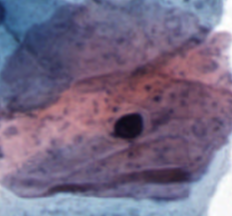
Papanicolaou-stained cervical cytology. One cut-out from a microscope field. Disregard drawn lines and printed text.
{"finding": "superficial squamous cell(s)", "category": "normal cellular component"}